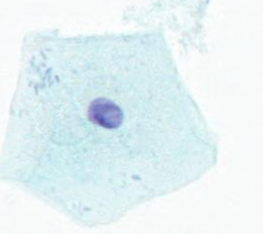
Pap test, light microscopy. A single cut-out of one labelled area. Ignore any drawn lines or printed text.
Read as intermediate squamous cell(s).